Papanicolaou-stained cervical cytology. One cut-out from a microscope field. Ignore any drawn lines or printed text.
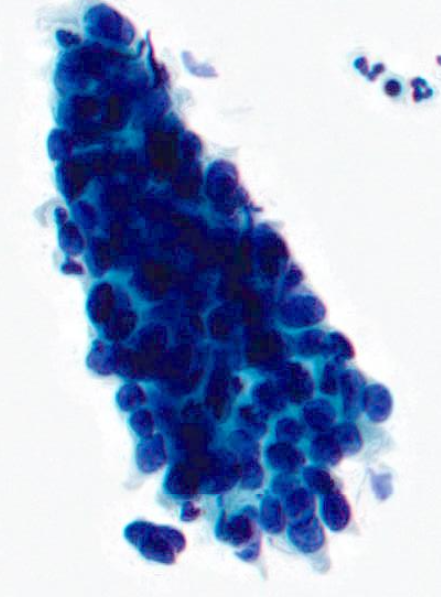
Finding: atypical endocervical cells, favor neoplastic
Category: epithelial cell abnormality, glandular